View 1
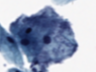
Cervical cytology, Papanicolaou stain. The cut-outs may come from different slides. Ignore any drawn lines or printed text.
The finding here is Gardnerella vaginalis.
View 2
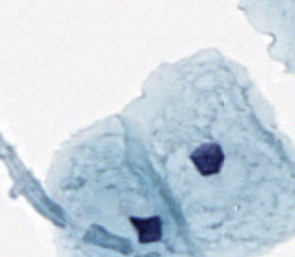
The finding here is intermediate squamous cell(s).
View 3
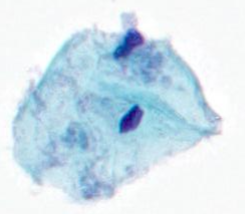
Intermediate squamous cell(s). Category: normal cellular component.
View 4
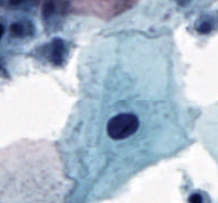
Interpretation: intermediate squamous cell(s).
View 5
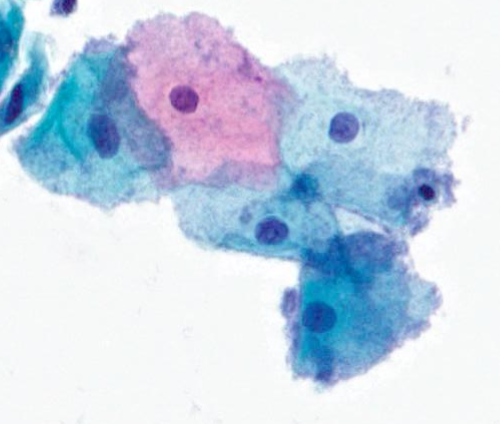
The finding here is intermediate squamous cell(s).